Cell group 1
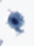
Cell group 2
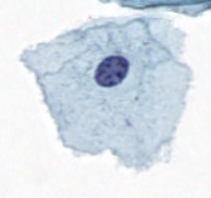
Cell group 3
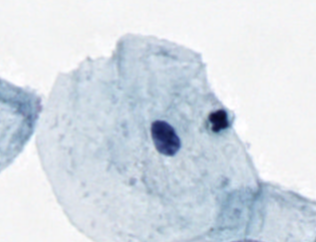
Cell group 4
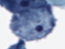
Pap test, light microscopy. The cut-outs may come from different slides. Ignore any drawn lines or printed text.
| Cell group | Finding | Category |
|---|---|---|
| 1 | squamous metaplasia | non-neoplastic finding |
| 2 | intermediate squamous cell(s) | normal cellular component |
| 3 | intermediate squamous cell(s) | normal cellular component |
| 4 | shift in flora suggestive of bacterial vaginosis | organism |